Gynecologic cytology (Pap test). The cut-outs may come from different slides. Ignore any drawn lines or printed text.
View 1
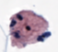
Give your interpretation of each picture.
The finding here is superficial squamous cell(s).
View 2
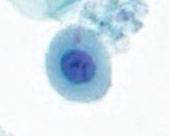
Seen here: squamous metaplasia (category: non-neoplastic finding).
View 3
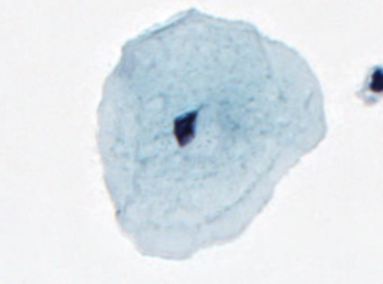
Superficial squamous cell(s).